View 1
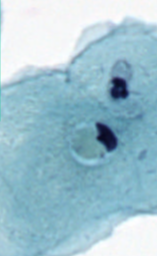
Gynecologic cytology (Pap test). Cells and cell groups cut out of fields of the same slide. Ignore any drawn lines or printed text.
Read as superficial squamous cell(s).
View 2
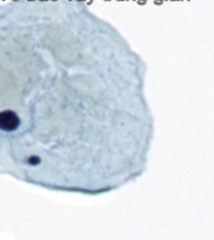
The finding here is superficial squamous cell(s).
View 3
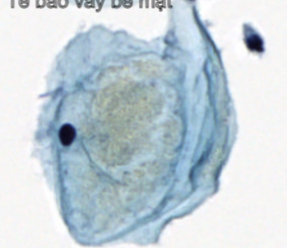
This shows superficial squamous cell(s).
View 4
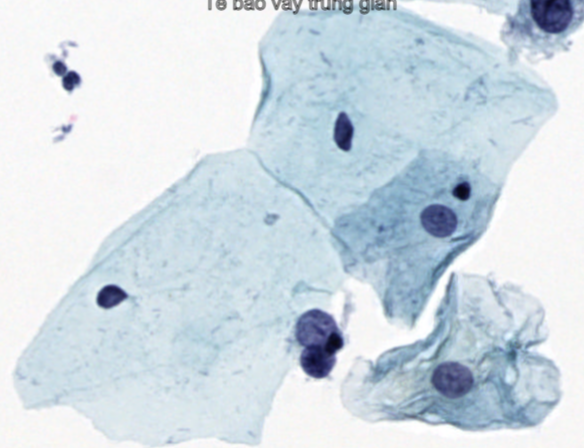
Seen here: intermediate squamous cell(s) (category: normal cellular component).